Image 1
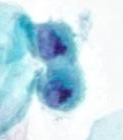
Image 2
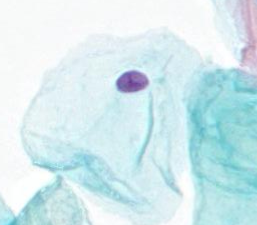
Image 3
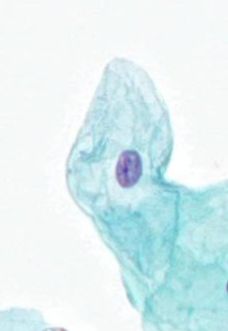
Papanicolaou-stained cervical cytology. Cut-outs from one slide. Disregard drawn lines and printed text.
Image 1: endocervical glandular cell(s)
Image 2: intermediate squamous cell(s)
Image 3: intermediate squamous cell(s)